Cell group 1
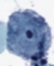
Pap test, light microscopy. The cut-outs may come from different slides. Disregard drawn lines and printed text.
Gardnerella vaginalis.
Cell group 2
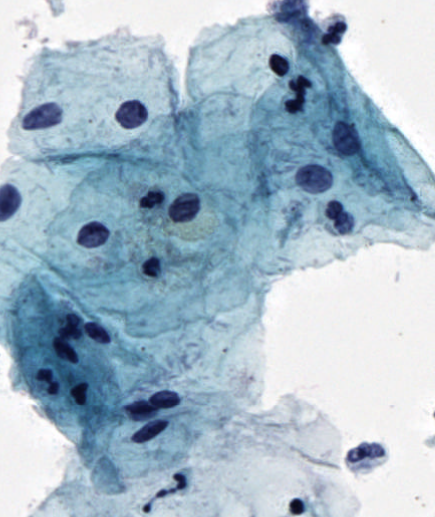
Interpretation: intermediate squamous cell(s).
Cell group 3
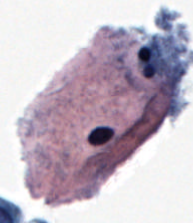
Superficial squamous cell(s).
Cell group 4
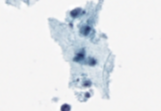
Interpretation: Trichomonas vaginalis.
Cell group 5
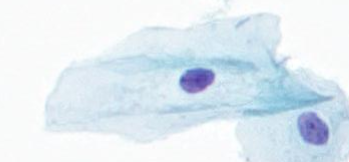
Intermediate squamous cell(s).